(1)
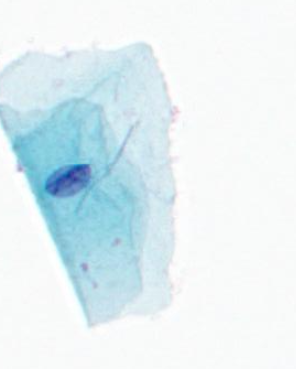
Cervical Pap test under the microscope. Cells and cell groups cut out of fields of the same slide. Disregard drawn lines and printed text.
{"finding": "intermediate squamous cell(s)", "category": "normal cellular component"}
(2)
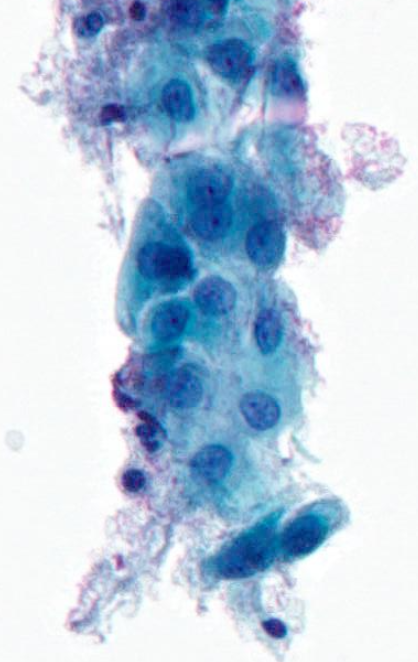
{"finding": "squamous metaplasia", "category": "non-neoplastic finding"}
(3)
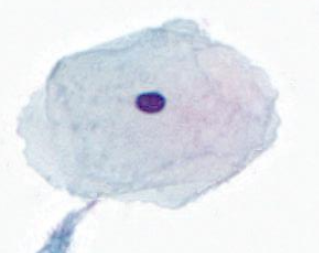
{"finding": "superficial squamous cell(s)", "category": "normal cellular component"}